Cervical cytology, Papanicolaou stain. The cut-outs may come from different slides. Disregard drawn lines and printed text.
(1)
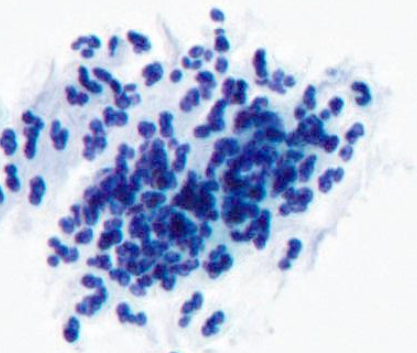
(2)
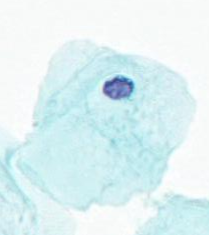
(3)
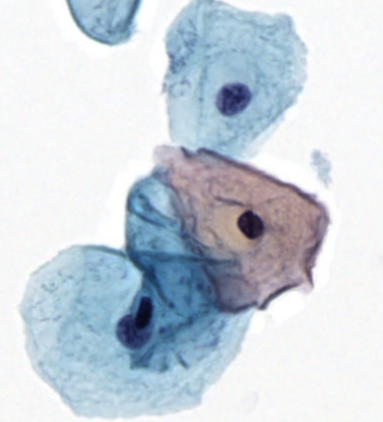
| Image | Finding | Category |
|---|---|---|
| 1 | polymorphonuclear neutrophil(s) | - |
| 2 | intermediate squamous cell(s) | normal cellular component |
| 3 | superficial squamous cell(s) | normal cellular component |